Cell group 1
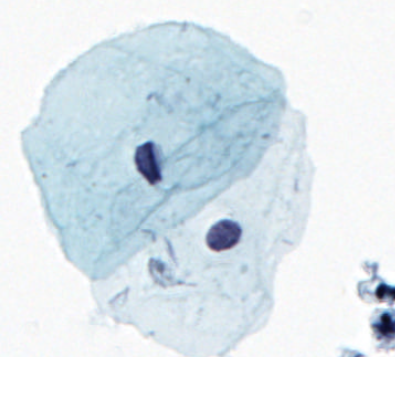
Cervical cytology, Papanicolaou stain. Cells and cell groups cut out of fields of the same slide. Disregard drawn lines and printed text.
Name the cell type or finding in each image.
Intermediate squamous cell(s).
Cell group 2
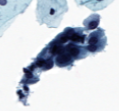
Atypical squamous cells of undetermined significance (ASC-US).
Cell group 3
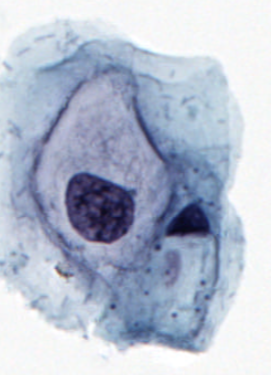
The finding here is LSIL.
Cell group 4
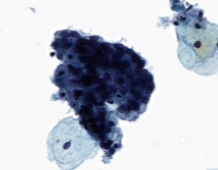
This shows atypical squamous cells of undetermined significance (ASC-US).
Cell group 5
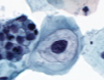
Read as LSIL.
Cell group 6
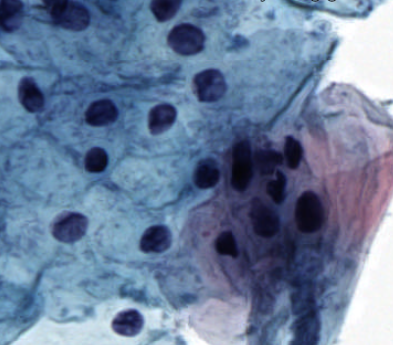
This shows intermediate squamous cell(s).